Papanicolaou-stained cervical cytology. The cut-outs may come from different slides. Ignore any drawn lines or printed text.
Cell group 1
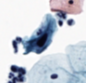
Finding: LSIL
Category: epithelial cell abnormality, squamous
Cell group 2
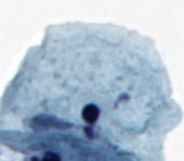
Finding: superficial squamous cell(s)
Category: normal cellular component
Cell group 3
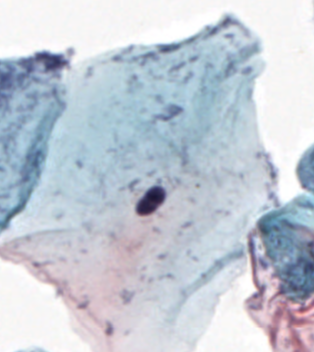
Finding: superficial squamous cell(s)
Category: normal cellular component